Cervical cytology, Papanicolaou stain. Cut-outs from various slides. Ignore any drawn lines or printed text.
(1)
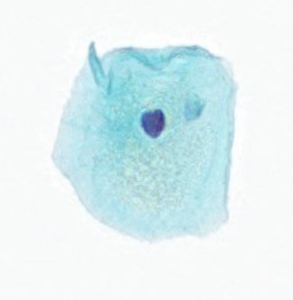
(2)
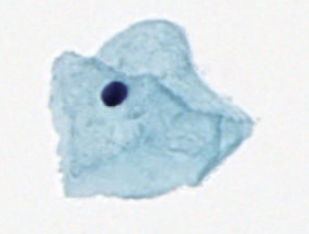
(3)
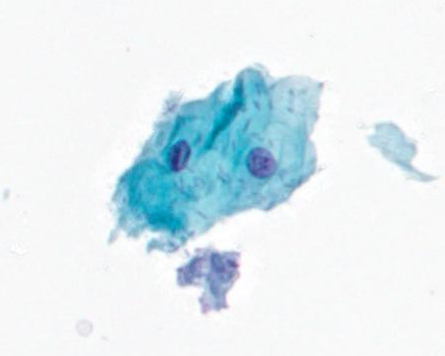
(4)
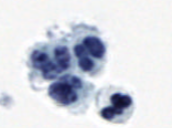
Image 1: intermediate squamous cell(s)
Image 2: superficial squamous cell(s)
Image 3: intermediate squamous cell(s)
Image 4: polymorphonuclear neutrophil(s)